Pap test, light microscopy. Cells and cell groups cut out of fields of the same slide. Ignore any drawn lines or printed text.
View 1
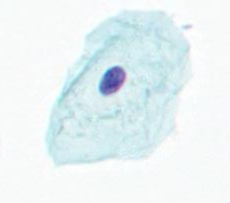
Seen here: intermediate squamous cell(s) (category: normal cellular component).
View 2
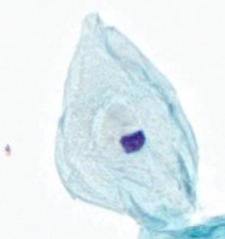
Read as superficial squamous cell(s).